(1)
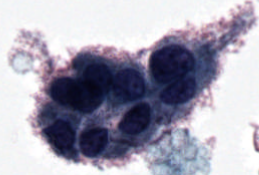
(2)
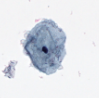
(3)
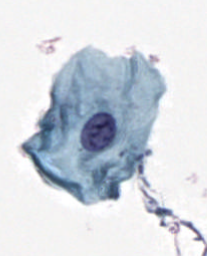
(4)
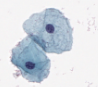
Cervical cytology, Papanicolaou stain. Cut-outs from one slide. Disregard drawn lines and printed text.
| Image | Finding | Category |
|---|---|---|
| 1 | atypical glandular cells, NOS | epithelial cell abnormality, glandular |
| 2 | intermediate squamous cell(s) | normal cellular component |
| 3 | intermediate squamous cell(s) | normal cellular component |
| 4 | intermediate squamous cell(s) | normal cellular component |